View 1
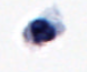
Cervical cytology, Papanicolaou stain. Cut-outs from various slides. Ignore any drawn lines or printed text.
The finding here is neutrophil(s).
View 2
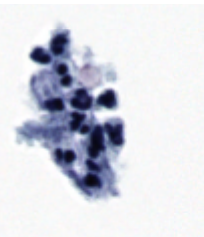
The finding here is neutrophil(s).
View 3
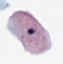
The finding here is superficial squamous cell(s).